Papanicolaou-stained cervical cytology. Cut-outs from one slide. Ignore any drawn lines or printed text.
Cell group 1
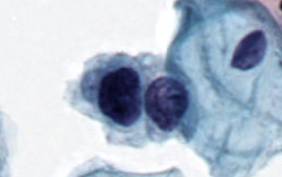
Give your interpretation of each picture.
Interpretation: HSIL.
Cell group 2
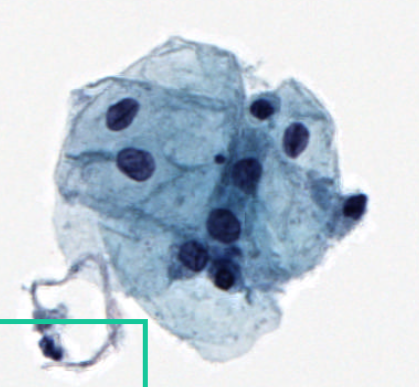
Intermediate squamous cell(s).
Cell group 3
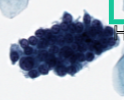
Endocervical glandular cell(s). Category: normal cellular component.
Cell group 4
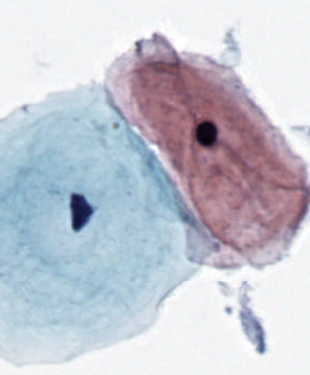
The finding here is superficial squamous cell(s).